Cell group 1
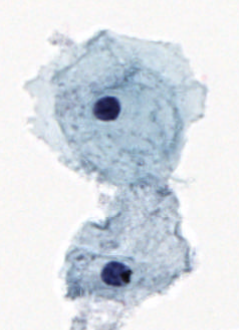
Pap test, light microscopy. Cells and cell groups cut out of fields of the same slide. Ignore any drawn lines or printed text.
Finding: superficial squamous cell(s)
Category: normal cellular component
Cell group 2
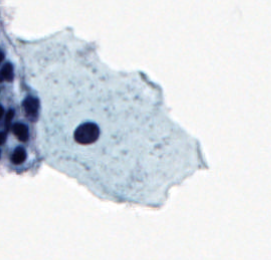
Finding: superficial squamous cell(s)
Category: normal cellular component
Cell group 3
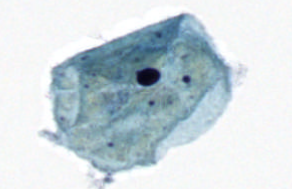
Finding: superficial squamous cell(s)
Category: normal cellular component
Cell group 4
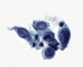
Finding: HSIL
Category: epithelial cell abnormality, squamous